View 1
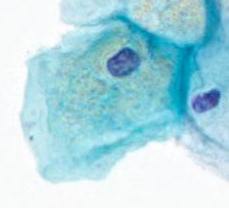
Papanicolaou-stained cervical cytology.
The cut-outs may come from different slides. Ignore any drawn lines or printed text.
Finding: intermediate squamous cell(s)
Category: normal cellular component
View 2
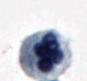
Finding: polymorphonuclear neutrophil(s)
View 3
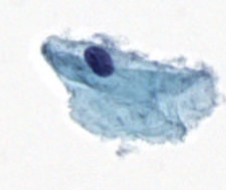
Finding: intermediate squamous cell(s)
Category: normal cellular component
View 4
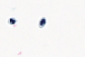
Finding: polymorphonuclear neutrophil(s)
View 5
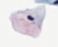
Finding: superficial squamous cell(s)
Category: normal cellular component
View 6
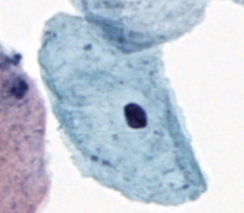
Finding: superficial squamous cell(s)
Category: normal cellular component
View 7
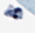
Finding: polymorphonuclear neutrophil(s)
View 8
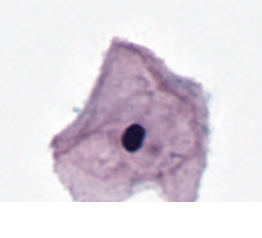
Finding: superficial squamous cell(s)
Category: normal cellular component